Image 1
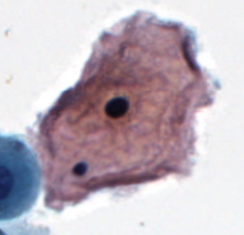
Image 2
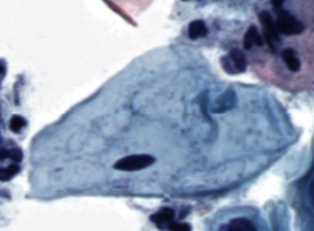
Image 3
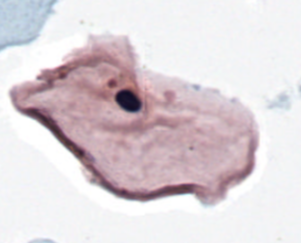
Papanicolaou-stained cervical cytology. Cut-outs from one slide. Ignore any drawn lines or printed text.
Image 1: superficial squamous cell(s)
Image 2: superficial squamous cell(s)
Image 3: superficial squamous cell(s)